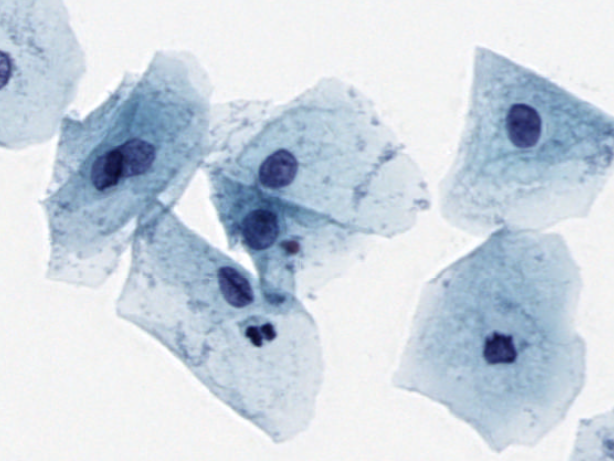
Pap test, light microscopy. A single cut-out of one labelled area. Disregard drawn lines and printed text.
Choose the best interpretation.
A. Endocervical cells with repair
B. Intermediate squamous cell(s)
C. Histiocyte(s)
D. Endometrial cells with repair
B. Intermediate squamous cell(s)